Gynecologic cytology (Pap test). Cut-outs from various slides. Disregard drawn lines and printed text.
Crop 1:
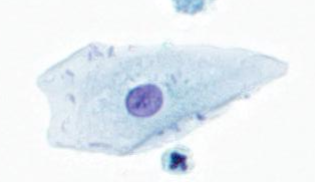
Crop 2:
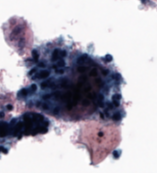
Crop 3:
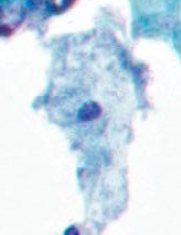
{"crop_1": "intermediate squamous cell(s)", "crop_2": "Gardnerella vaginalis", "crop_3": "Gardnerella vaginalis"}